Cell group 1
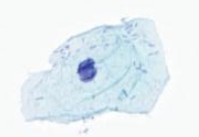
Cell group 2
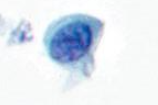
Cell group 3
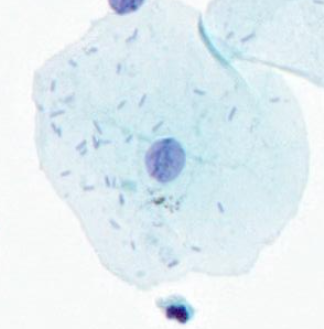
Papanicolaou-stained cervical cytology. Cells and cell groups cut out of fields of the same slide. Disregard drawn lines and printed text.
{"cell_group_1": "intermediate squamous cell(s)", "cell_group_2": "parabasal cell(s)", "cell_group_3": "intermediate squamous cell(s)"}